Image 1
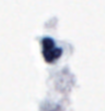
Gynecologic cytology (Pap test).
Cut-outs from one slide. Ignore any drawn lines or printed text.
Interpretation: polymorphonuclear neutrophil(s).
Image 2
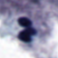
Polymorphonuclear neutrophil(s).
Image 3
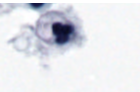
This shows polymorphonuclear neutrophil(s).
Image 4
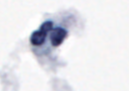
Polymorphonuclear neutrophil(s).
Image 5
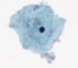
Superficial squamous cell(s). Category: normal cellular component.
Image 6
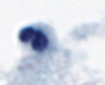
Interpretation: polymorphonuclear neutrophil(s).
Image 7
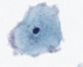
Read as superficial squamous cell(s).
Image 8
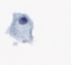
Intermediate squamous cell(s). Category: normal cellular component.